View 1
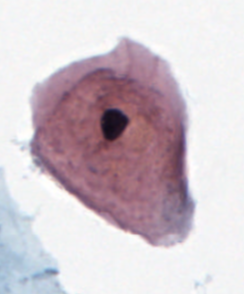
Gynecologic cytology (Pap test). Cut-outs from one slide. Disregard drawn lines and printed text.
Finding: superficial squamous cell(s)
Category: normal cellular component
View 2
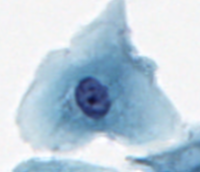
Finding: intermediate squamous cell(s)
Category: normal cellular component
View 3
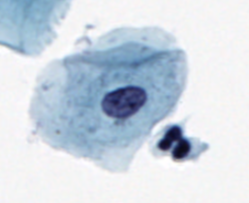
Finding: intermediate squamous cell(s)
Category: normal cellular component
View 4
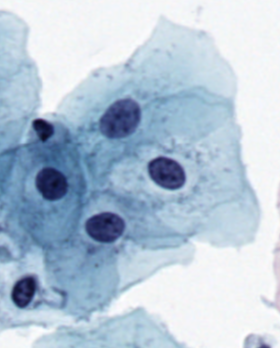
Finding: intermediate squamous cell(s)
Category: normal cellular component
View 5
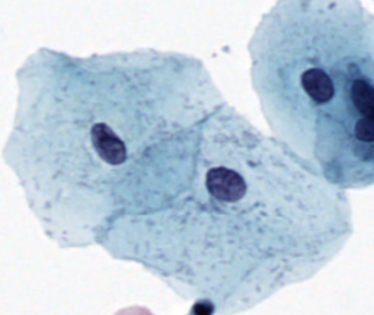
Finding: intermediate squamous cell(s)
Category: normal cellular component
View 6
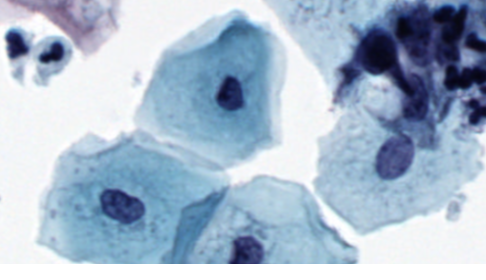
Finding: intermediate squamous cell(s)
Category: normal cellular component